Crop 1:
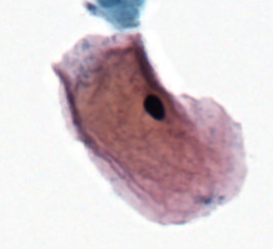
Cervical cytology, Papanicolaou stain.
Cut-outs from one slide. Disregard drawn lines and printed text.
This shows superficial squamous cell(s).
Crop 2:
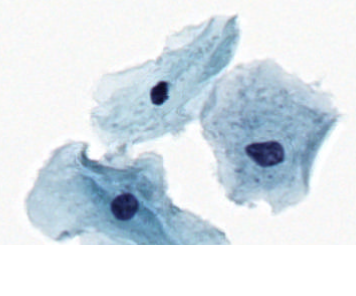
This shows intermediate squamous cell(s).
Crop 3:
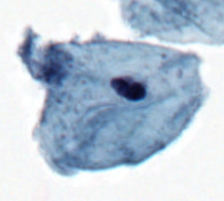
Seen here: intermediate squamous cell(s) (category: normal cellular component).
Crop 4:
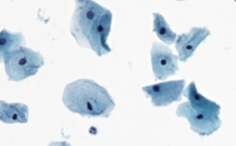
Interpretation: intermediate squamous cell(s).
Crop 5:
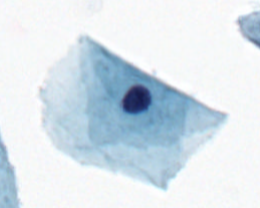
Intermediate squamous cell(s).
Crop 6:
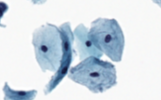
Intermediate squamous cell(s).
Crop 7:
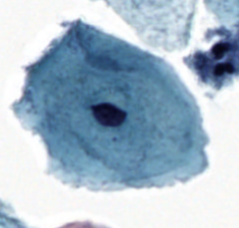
The finding here is intermediate squamous cell(s).
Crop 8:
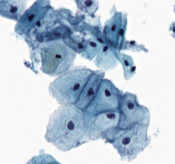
This shows intermediate squamous cell(s).